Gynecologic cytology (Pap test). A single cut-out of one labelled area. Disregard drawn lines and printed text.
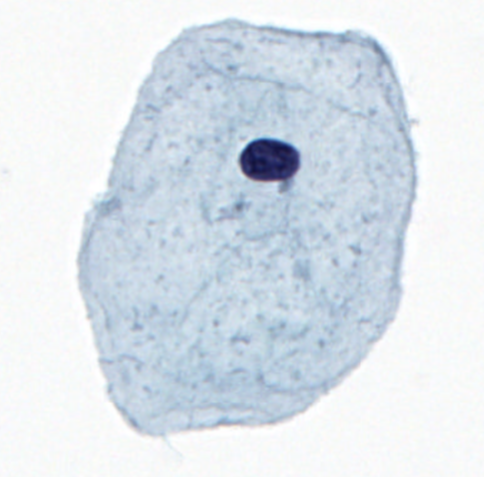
{"finding": "intermediate squamous cell(s)", "category": "normal cellular component"}